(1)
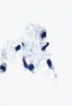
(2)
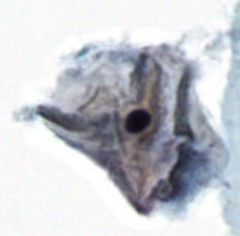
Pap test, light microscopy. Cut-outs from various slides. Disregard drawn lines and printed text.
Image 1: polymorphonuclear neutrophil(s)
Image 2: superficial squamous cell(s)